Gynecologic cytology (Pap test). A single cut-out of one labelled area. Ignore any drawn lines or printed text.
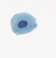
{"finding": "parabasal cell(s)", "category": "normal cellular component"}